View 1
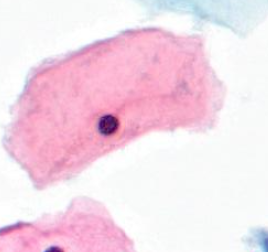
Gynecologic cytology (Pap test).
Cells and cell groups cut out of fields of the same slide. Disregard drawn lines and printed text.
Seen here: superficial squamous cell(s) (category: normal cellular component).
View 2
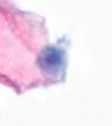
Trichomonas vaginalis.
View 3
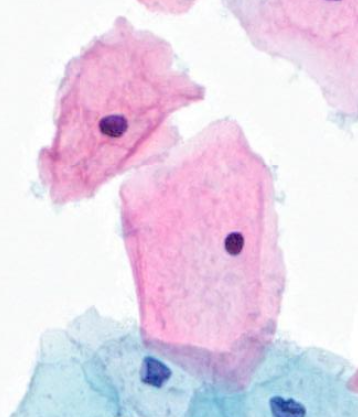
Superficial squamous cell(s). Category: normal cellular component.
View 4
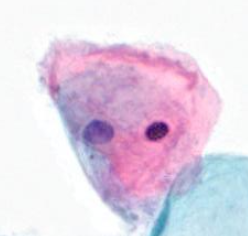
Superficial squamous cell(s).
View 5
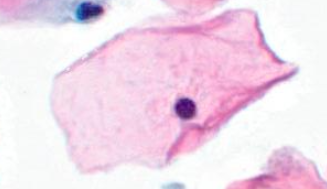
Seen here: superficial squamous cell(s) (category: normal cellular component).
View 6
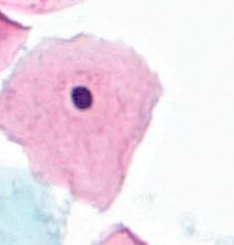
Interpretation: superficial squamous cell(s).